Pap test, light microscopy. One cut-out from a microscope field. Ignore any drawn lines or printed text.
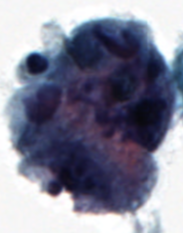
Finding: endocervical cell(s)
Category: normal cellular component